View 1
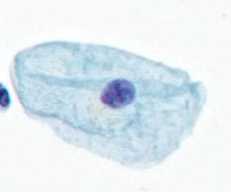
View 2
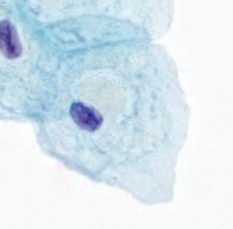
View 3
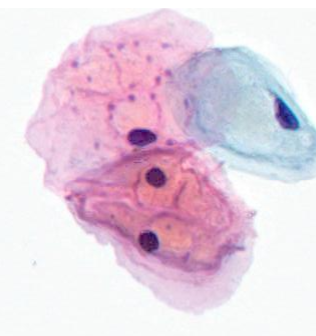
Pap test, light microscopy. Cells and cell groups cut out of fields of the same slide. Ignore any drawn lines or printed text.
View 1: intermediate squamous cell(s)
View 2: intermediate squamous cell(s)
View 3: superficial squamous cell(s)